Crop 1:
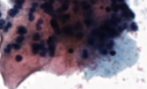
Pap test, light microscopy.
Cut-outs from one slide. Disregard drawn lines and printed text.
Gardnerella vaginalis (shift in flora suggestive of bacterial vaginosis).
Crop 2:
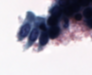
The finding here is endocervical cell(s).
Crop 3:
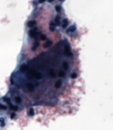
This shows Gardnerella vaginalis (shift in flora suggestive of bacterial vaginosis).
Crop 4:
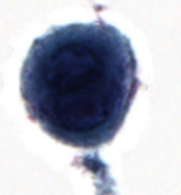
Interpretation: cell(s) infected with herpes simplex virus (HSV).
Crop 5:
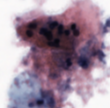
Gardnerella vaginalis (shift in flora suggestive of bacterial vaginosis).
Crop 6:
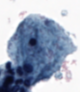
Seen here: Gardnerella vaginalis (shift in flora suggestive of bacterial vaginosis) (category: organism).